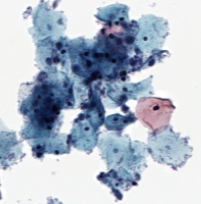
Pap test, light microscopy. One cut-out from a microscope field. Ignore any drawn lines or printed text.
Interpretation: Gardnerella vaginalis (shift in flora suggestive of bacterial vaginosis).